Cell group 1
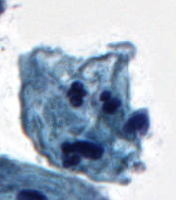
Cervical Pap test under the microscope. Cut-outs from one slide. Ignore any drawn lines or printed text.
Read as intermediate squamous cell(s).
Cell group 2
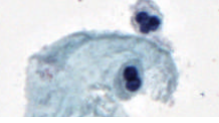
Intermediate squamous cell(s).